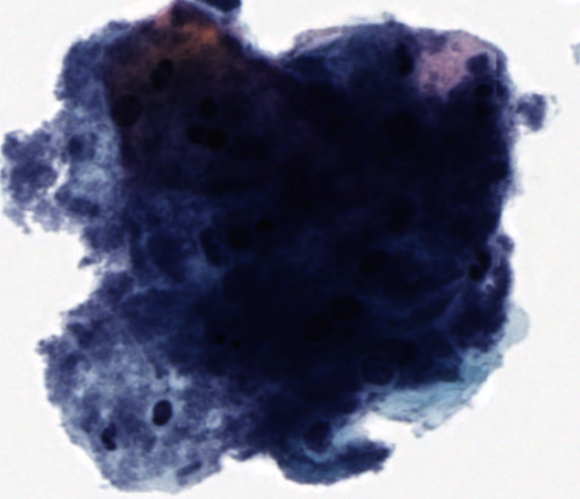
Pap test, light microscopy.
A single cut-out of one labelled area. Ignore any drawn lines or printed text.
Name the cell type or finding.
Read as Gardnerella vaginalis.